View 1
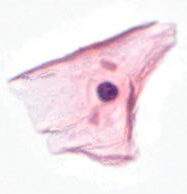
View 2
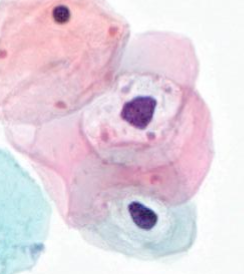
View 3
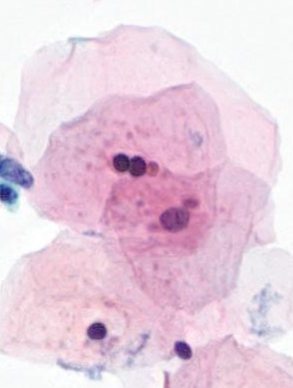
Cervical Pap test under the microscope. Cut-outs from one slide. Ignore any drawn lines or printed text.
View 1: superficial squamous cell(s)
View 2: low-grade squamous intraepithelial lesion (LSIL)
View 3: superficial squamous cell(s)